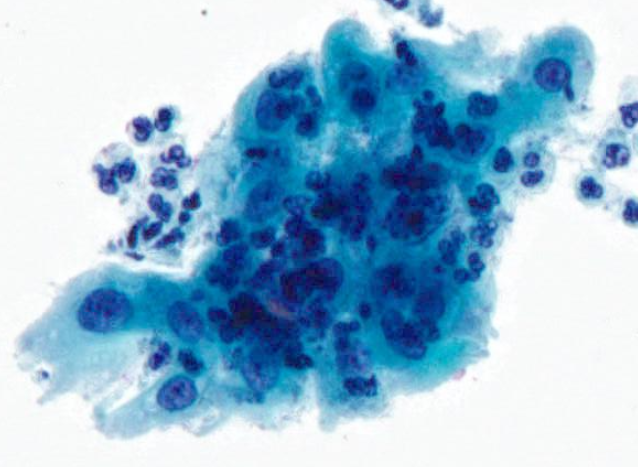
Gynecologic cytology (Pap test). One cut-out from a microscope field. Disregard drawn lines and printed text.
Finding: squamous metaplasia
Category: non-neoplastic finding